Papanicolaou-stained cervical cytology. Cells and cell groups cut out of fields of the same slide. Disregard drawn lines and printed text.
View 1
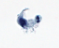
{"finding": "ASC-H", "category": "epithelial cell abnormality, squamous"}
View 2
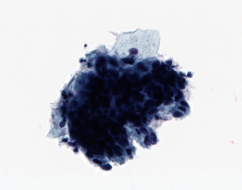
{"finding": "HSIL", "category": "epithelial cell abnormality, squamous"}
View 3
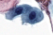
{"finding": "ASC-US", "category": "epithelial cell abnormality, squamous"}